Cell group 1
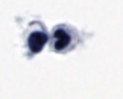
Papanicolaou-stained cervical cytology.
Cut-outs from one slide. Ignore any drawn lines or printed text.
Interpretation: polymorphonuclear neutrophil(s).
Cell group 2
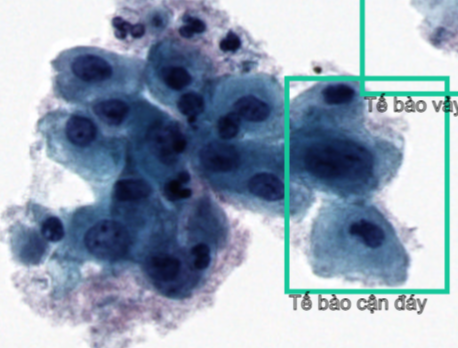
This shows parabasal cell(s).
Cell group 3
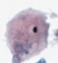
Read as superficial squamous cell(s).
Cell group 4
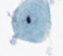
Seen here: superficial squamous cell(s) (category: normal cellular component).
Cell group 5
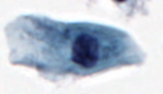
Read as intermediate squamous cell(s).
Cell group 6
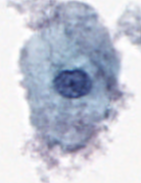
Seen here: intermediate squamous cell(s) (category: normal cellular component).
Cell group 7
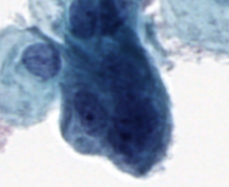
This shows parabasal cell(s).
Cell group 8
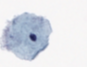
Superficial squamous cell(s).